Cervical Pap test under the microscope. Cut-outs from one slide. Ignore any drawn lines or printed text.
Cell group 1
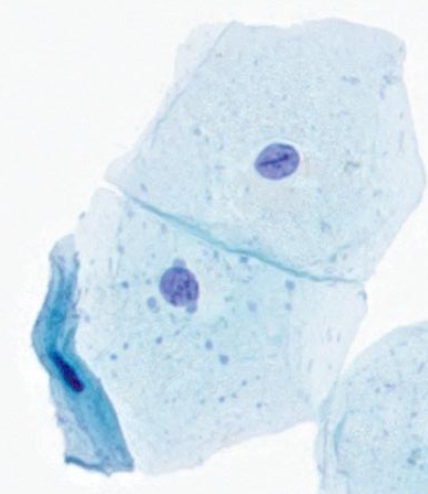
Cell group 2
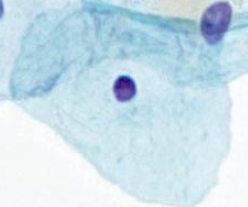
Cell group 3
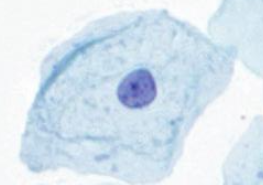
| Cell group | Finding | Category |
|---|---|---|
| 1 | intermediate squamous cell(s) | normal cellular component |
| 2 | superficial squamous cell(s) | normal cellular component |
| 3 | intermediate squamous cell(s) | normal cellular component |